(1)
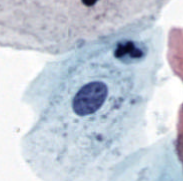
Papanicolaou-stained cervical cytology.
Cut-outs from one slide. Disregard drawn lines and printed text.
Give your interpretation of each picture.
Intermediate squamous cell(s).
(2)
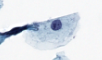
Intermediate squamous cell(s).
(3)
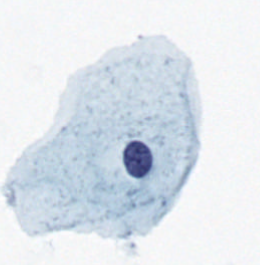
Intermediate squamous cell(s).
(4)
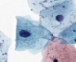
Intermediate squamous cell(s). Category: normal cellular component.
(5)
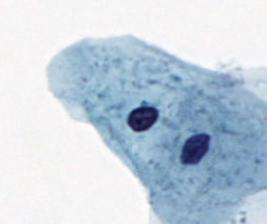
The finding here is superficial squamous cell(s).
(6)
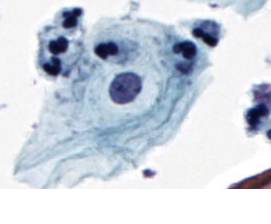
Read as intermediate squamous cell(s).
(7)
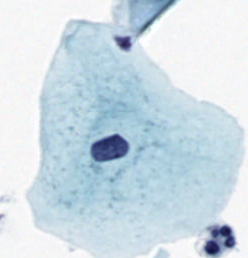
The finding here is superficial squamous cell(s).
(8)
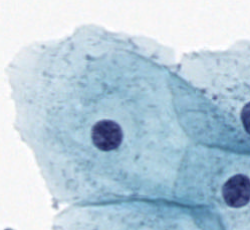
Interpretation: superficial squamous cell(s).